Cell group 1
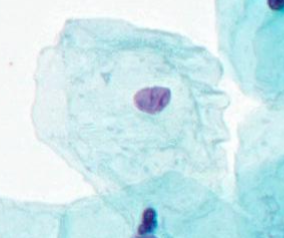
Pap test, light microscopy.
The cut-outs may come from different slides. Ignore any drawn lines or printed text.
Seen here: intermediate squamous cell(s) (category: normal cellular component).
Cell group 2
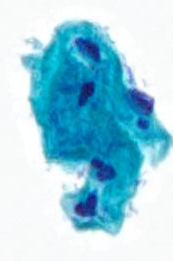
Seen here: squamous metaplasia (category: non-neoplastic finding).
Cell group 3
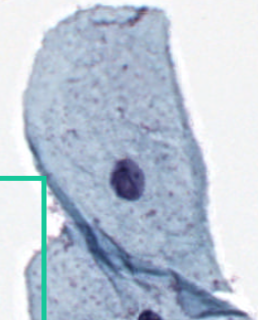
Seen here: intermediate squamous cell(s) (category: normal cellular component).
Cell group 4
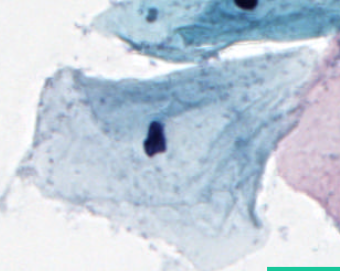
This shows superficial squamous cell(s).
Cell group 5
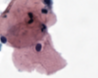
This shows superficial squamous cell(s).